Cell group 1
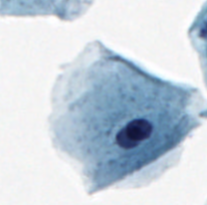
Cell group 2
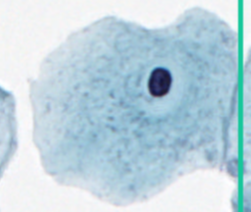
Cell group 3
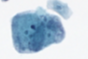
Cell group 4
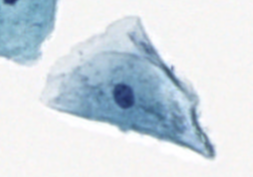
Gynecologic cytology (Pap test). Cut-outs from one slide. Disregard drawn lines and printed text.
Cell group 1: intermediate squamous cell(s)
Cell group 2: intermediate squamous cell(s)
Cell group 3: superficial squamous cell(s)
Cell group 4: intermediate squamous cell(s)